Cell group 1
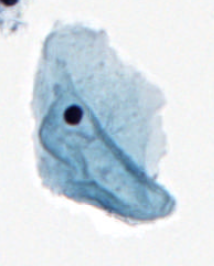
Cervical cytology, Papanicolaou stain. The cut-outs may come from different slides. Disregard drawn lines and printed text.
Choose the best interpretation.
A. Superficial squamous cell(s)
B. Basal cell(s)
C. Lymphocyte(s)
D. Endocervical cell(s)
A. Superficial squamous cell(s)
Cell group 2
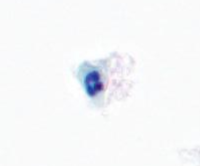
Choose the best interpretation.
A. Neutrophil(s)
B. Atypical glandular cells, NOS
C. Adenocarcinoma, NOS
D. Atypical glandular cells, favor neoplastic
A. Neutrophil(s)
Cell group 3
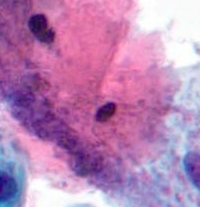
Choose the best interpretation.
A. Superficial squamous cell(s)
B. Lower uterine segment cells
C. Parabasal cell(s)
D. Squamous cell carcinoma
A. Superficial squamous cell(s)